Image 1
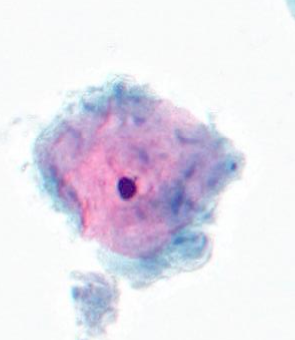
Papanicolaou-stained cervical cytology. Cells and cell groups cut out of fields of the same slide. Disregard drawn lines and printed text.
Superficial squamous cell(s). Category: normal cellular component.
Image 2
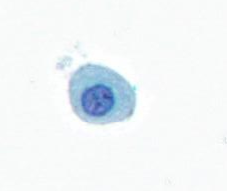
Seen here: parabasal cell(s) (category: normal cellular component).
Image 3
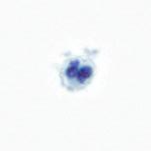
The finding here is neutrophil(s).